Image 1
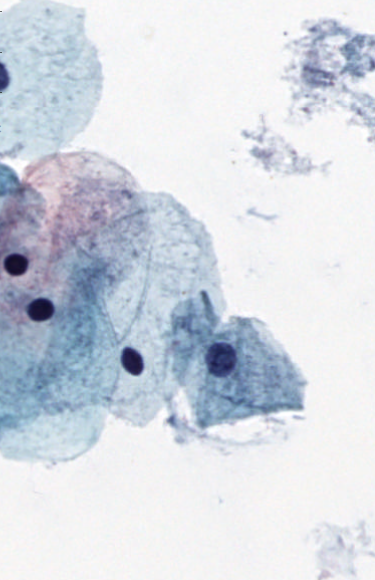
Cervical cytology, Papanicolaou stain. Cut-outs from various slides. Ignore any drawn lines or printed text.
Finding: intermediate squamous cell(s)
Category: normal cellular component
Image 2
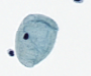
Finding: superficial squamous cell(s)
Category: normal cellular component
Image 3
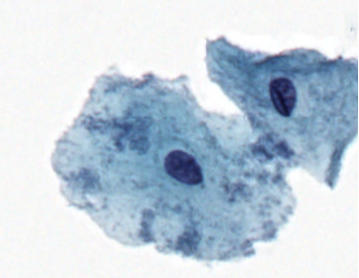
Finding: intermediate squamous cell(s)
Category: normal cellular component
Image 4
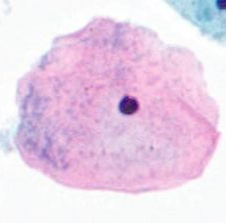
Finding: superficial squamous cell(s)
Category: normal cellular component
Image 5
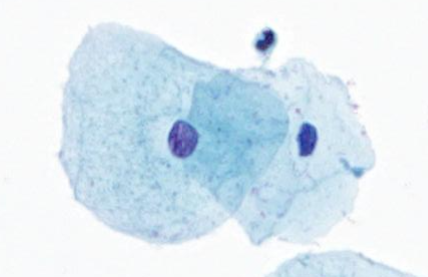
Finding: intermediate squamous cell(s)
Category: normal cellular component